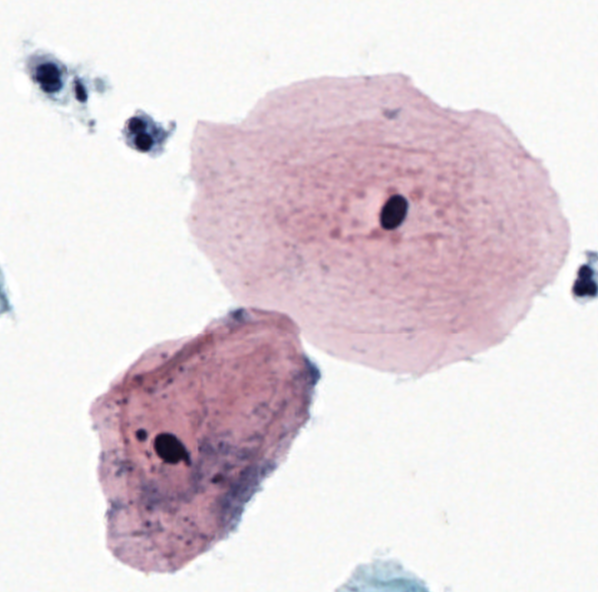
Papanicolaou-stained cervical cytology.
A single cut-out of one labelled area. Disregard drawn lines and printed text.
Superficial squamous cell(s). Category: normal cellular component.